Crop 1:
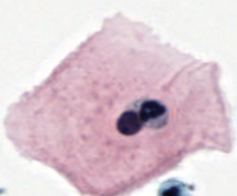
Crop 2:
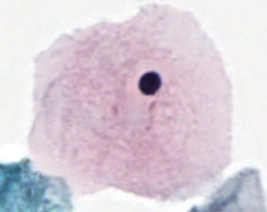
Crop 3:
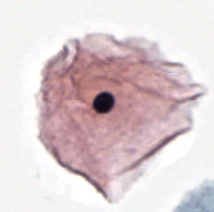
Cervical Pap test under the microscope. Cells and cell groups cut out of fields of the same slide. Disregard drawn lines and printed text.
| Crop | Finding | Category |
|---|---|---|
| 1 | superficial squamous cell(s) | normal cellular component |
| 2 | superficial squamous cell(s) | normal cellular component |
| 3 | superficial squamous cell(s) | normal cellular component |